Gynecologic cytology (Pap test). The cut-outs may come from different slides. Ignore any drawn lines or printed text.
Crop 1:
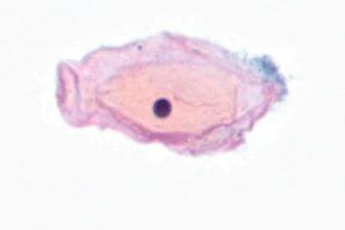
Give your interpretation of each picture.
Seen here: superficial squamous cell(s) (category: normal cellular component).
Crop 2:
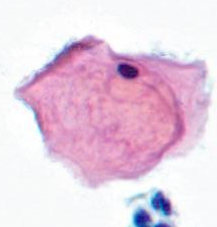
Seen here: superficial squamous cell(s) (category: normal cellular component).
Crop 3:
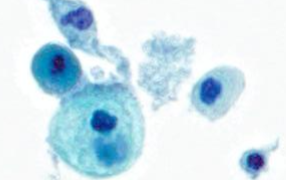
This shows squamous metaplasia.
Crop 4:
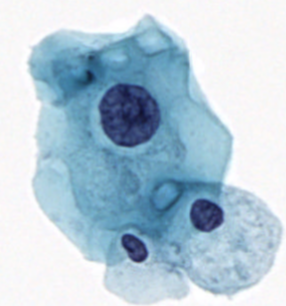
The finding here is low-grade squamous intraepithelial lesion (LSIL).
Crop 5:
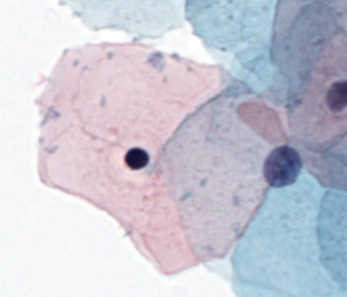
Read as superficial squamous cell(s).